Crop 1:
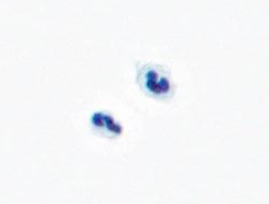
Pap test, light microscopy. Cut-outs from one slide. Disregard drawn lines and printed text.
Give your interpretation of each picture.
Interpretation: neutrophil(s).
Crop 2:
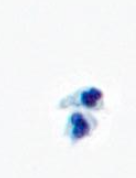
Interpretation: neutrophil(s).
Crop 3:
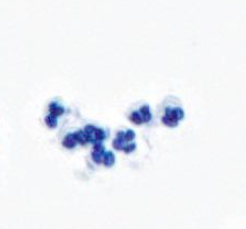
Neutrophil(s).